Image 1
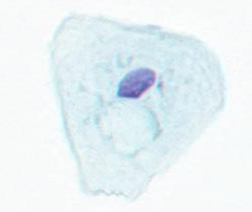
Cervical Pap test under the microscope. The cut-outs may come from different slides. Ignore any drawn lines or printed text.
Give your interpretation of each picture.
Read as intermediate squamous cell(s).
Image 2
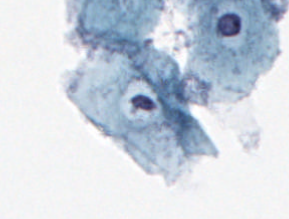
The finding here is squamous cell(s) with a perinuclear halo.
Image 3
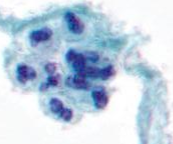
The finding here is neutrophil(s).
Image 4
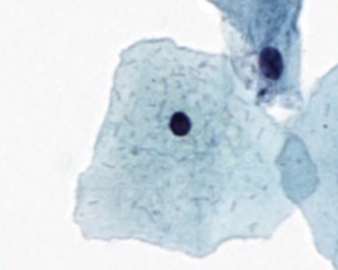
The finding here is superficial squamous cell(s).